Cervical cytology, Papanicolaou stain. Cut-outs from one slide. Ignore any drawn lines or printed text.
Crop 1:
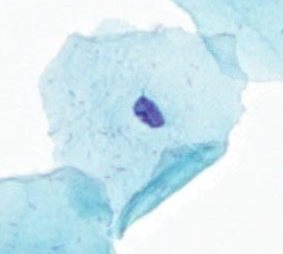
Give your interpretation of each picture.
The finding here is intermediate squamous cell(s).
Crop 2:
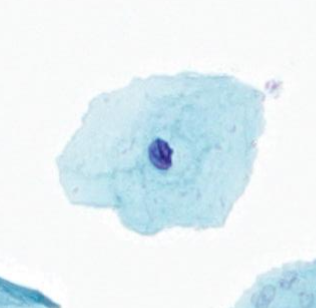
Seen here: intermediate squamous cell(s) (category: normal cellular component).
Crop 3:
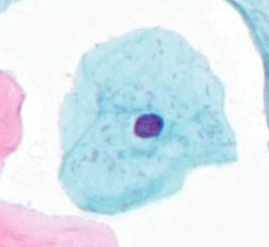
Read as intermediate squamous cell(s).
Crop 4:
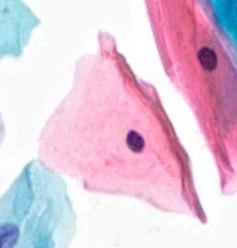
Superficial squamous cell(s). Category: normal cellular component.
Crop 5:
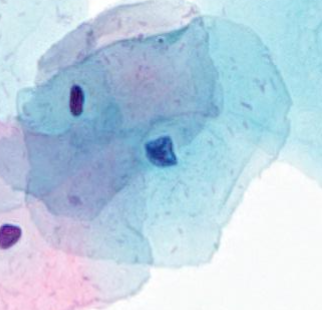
Intermediate squamous cell(s).
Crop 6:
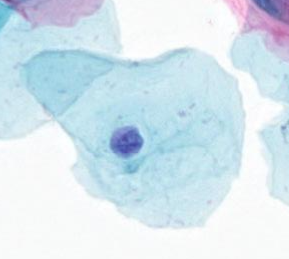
Intermediate squamous cell(s).
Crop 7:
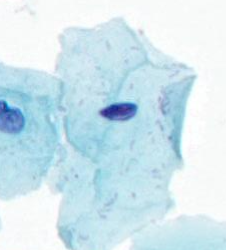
Superficial squamous cell(s). Category: normal cellular component.
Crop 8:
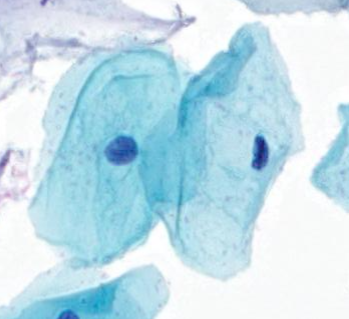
Interpretation: intermediate squamous cell(s).